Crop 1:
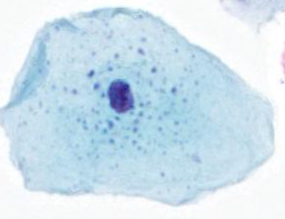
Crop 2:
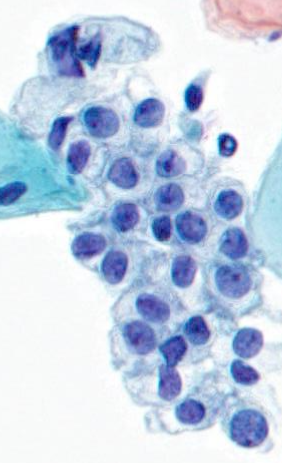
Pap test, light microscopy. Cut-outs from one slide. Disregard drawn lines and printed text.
Crop 1: intermediate squamous cell(s)
Crop 2: endocervical glandular cell(s)